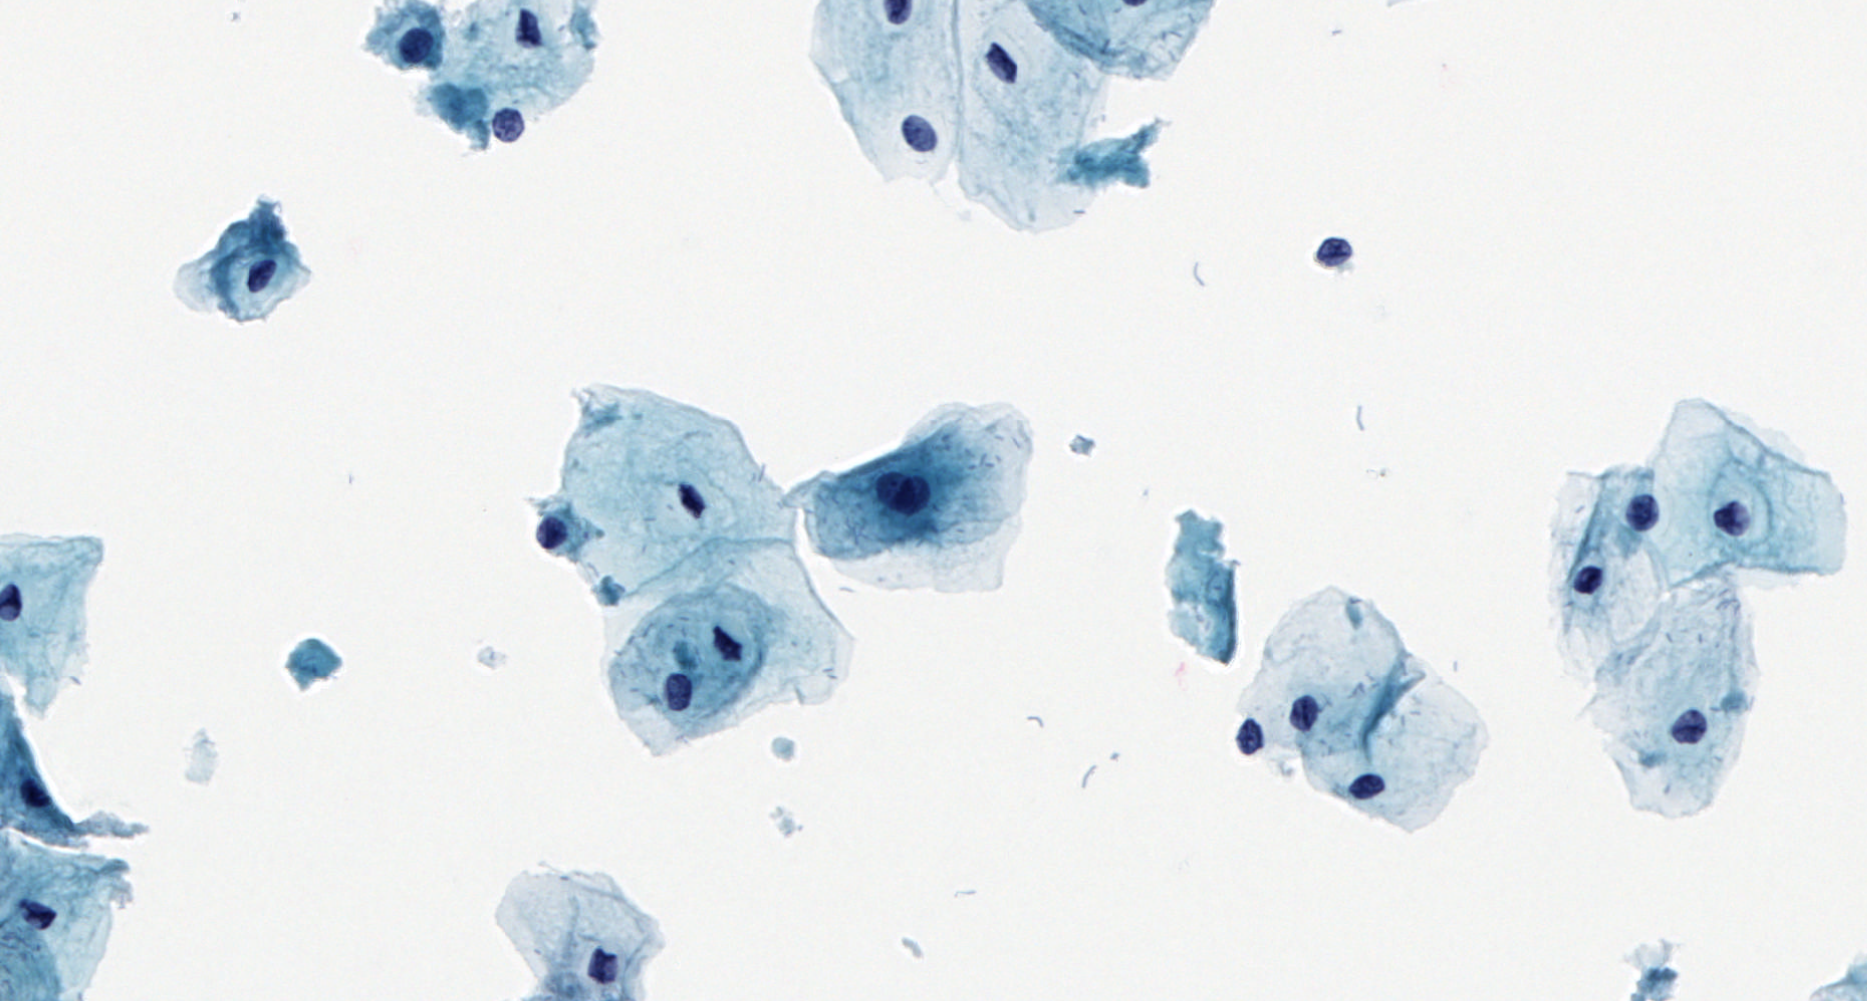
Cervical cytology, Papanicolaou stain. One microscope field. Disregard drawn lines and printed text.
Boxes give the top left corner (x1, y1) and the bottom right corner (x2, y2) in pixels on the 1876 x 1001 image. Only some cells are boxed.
Intermediate squamous cell(s) at x1=553, y1=329, x2=1056, y2=766